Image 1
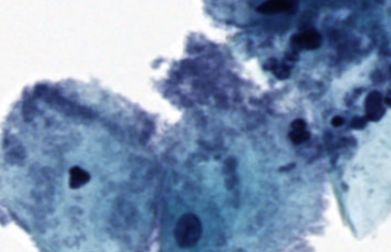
Gynecologic cytology (Pap test).
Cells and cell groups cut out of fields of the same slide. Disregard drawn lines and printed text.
{"finding": "Gardnerella vaginalis", "category": "organism"}
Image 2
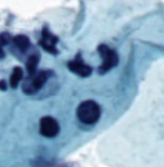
{"finding": "superficial squamous cell(s)", "category": "normal cellular component"}
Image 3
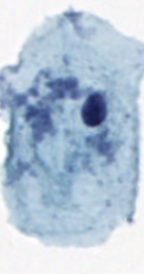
{"finding": "intermediate squamous cell(s)", "category": "normal cellular component"}